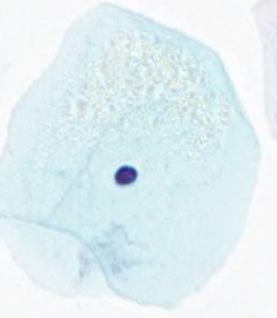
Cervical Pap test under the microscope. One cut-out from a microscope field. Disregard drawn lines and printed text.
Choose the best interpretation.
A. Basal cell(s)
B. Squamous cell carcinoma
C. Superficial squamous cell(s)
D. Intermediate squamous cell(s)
C. Superficial squamous cell(s)